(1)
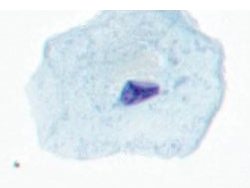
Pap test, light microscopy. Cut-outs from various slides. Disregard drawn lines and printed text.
Finding: intermediate squamous cell(s)
Category: normal cellular component
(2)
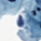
Finding: Trichomonas vaginalis
Category: organism